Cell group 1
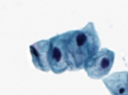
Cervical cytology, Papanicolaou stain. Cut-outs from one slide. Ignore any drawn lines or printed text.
Finding: LSIL
Category: epithelial cell abnormality, squamous
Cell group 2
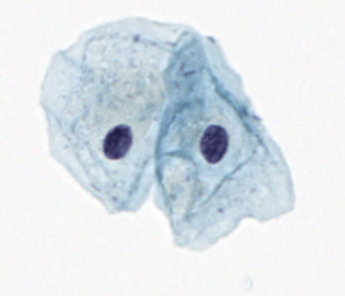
Finding: intermediate squamous cell(s)
Category: normal cellular component